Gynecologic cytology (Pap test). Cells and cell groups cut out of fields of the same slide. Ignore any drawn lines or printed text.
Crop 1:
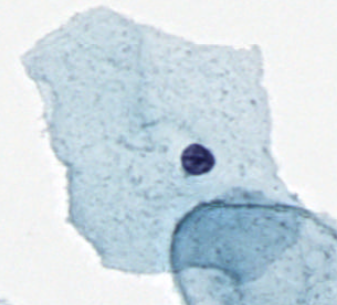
Intermediate squamous cell(s).
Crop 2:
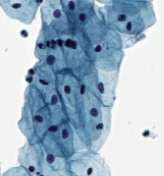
Interpretation: intermediate squamous cell(s).
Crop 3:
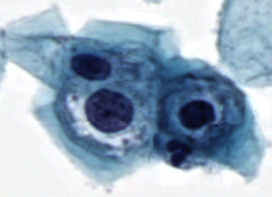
Low-grade squamous intraepithelial lesion (LSIL).
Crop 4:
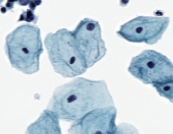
This shows intermediate squamous cell(s).
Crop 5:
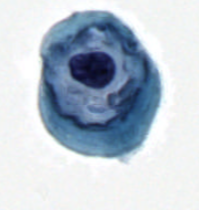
Low-grade squamous intraepithelial lesion (LSIL). Category: epithelial cell abnormality, squamous.